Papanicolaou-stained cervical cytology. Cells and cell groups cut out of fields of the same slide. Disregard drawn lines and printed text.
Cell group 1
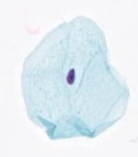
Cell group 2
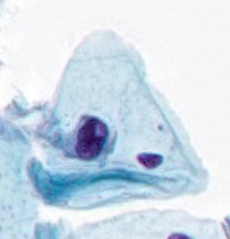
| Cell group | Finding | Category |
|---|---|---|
| 1 | intermediate squamous cell(s) | normal cellular component |
| 2 | intermediate squamous cell(s) | normal cellular component |